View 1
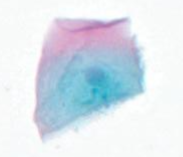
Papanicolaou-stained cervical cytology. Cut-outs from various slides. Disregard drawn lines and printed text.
{"finding": "intermediate squamous cell(s)", "category": "normal cellular component"}
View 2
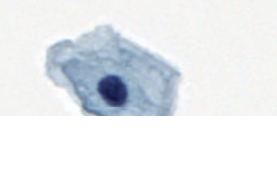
{"finding": "intermediate squamous cell(s)", "category": "normal cellular component"}
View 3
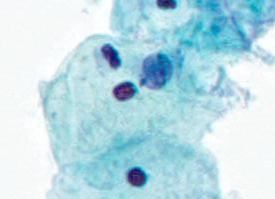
{"finding": "superficial squamous cell(s)", "category": "normal cellular component"}
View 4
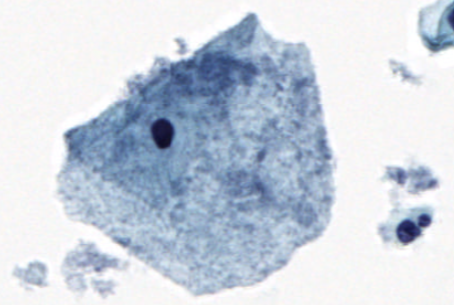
{"finding": "Gardnerella vaginalis", "category": "organism"}